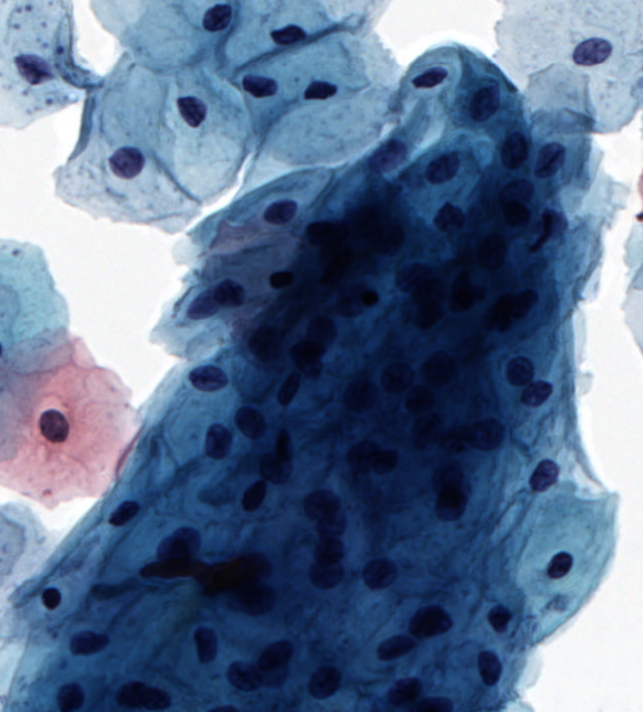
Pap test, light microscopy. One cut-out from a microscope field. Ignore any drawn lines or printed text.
{"finding": "ASC-US", "category": "epithelial cell abnormality, squamous"}